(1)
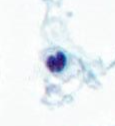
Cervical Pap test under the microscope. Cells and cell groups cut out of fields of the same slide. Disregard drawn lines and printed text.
{"finding": "neutrophil(s)"}
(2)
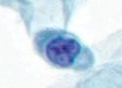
{"finding": "HSV-infected cell(s)", "category": "organism"}
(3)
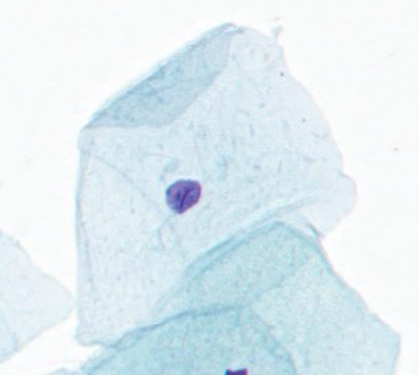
{"finding": "intermediate squamous cell(s)", "category": "normal cellular component"}